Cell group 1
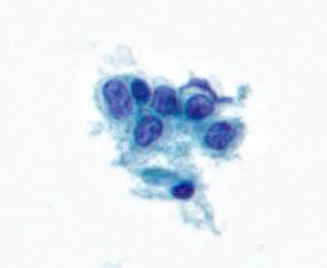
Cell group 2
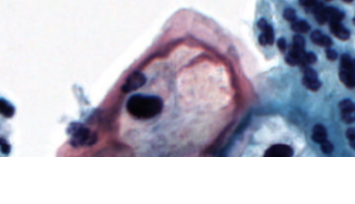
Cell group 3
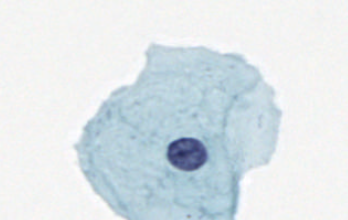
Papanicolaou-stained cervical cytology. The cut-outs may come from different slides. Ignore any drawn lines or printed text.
Cell group 1: parabasal cell(s)
Cell group 2: LSIL
Cell group 3: intermediate squamous cell(s)